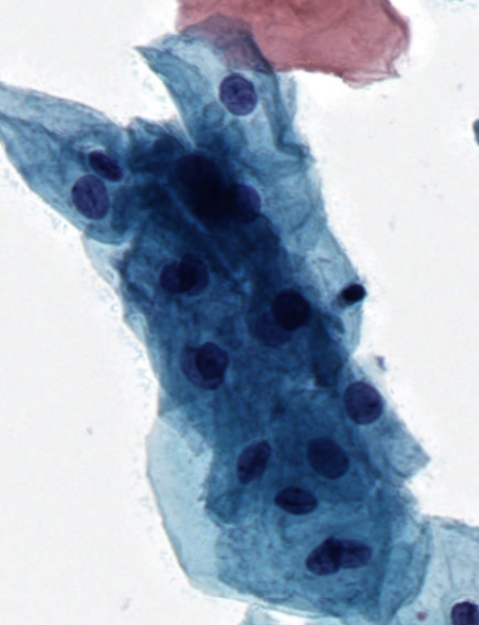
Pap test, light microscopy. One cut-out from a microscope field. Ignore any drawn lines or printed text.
Interpretation: intermediate squamous cell(s).